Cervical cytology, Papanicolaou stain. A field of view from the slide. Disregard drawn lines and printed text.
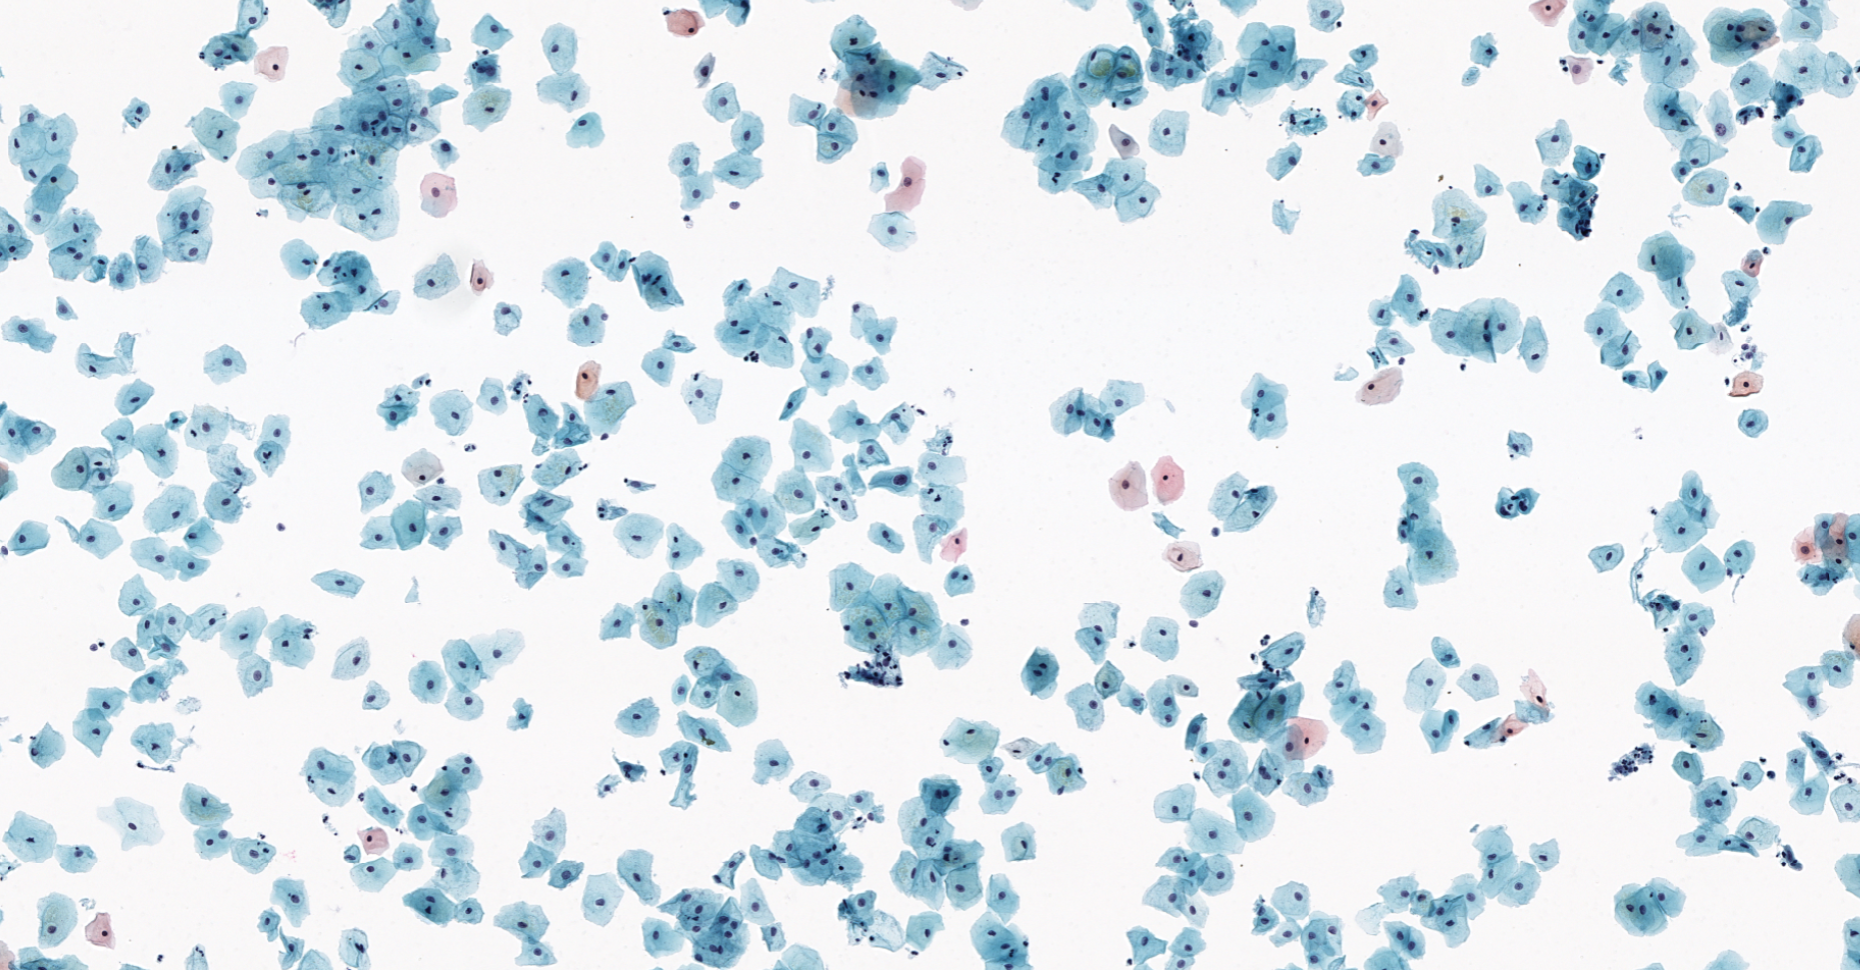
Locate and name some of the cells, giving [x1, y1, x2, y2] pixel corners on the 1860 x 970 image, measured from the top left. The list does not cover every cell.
Atypical squamous cells of undetermined significance (ASC-US) at [843, 447, 946, 512]